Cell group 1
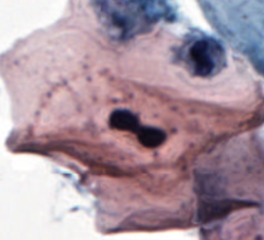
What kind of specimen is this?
Papanicolaou-stained cervical cytology.
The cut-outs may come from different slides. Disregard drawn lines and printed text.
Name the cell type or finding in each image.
This shows superficial squamous cell(s).
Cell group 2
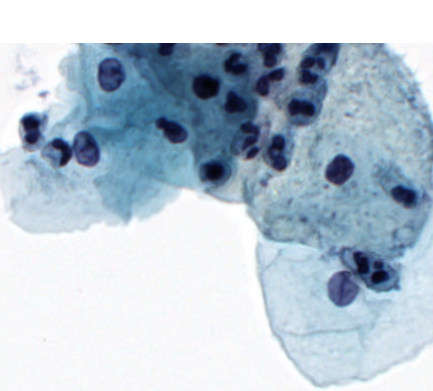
Interpretation: intermediate squamous cell(s).
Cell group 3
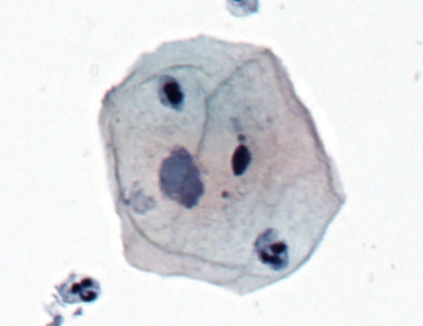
Intermediate squamous cell(s).
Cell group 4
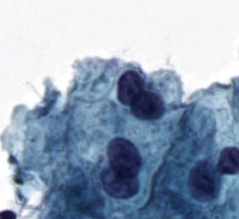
This shows LSIL.
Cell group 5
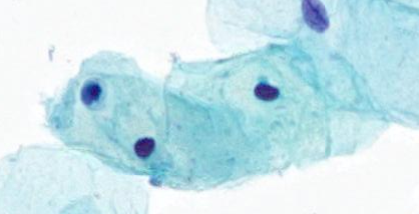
Superficial squamous cell(s).